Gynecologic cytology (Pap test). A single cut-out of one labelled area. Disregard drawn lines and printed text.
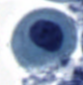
{"finding": "parabasal cell(s)", "category": "normal cellular component"}